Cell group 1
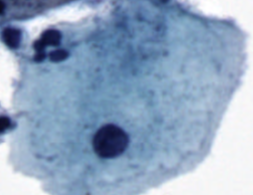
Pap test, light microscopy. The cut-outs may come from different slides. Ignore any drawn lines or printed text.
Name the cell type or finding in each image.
Seen here: superficial squamous cell(s) (category: normal cellular component).
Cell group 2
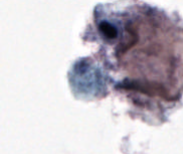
Interpretation: Trichomonas vaginalis.
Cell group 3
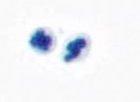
Read as polymorphonuclear neutrophil(s).
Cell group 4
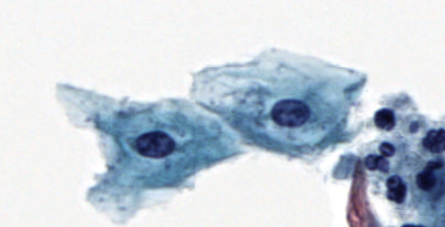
Intermediate squamous cell(s). Category: normal cellular component.
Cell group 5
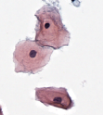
The finding here is superficial squamous cell(s).